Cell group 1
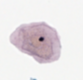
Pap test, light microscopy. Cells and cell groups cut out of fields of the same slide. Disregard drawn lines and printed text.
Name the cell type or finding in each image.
This shows superficial squamous cell(s).
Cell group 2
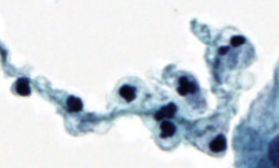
Interpretation: polymorphonuclear neutrophil(s).
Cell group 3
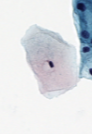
Read as superficial squamous cell(s).
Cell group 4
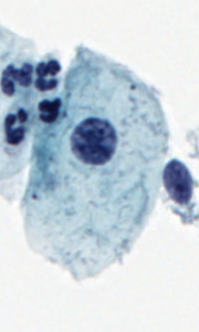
This shows intermediate squamous cell(s).
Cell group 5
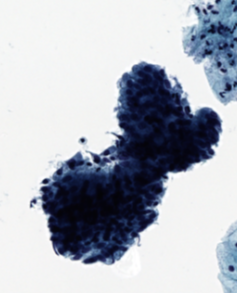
Endocervical glandular cell(s).